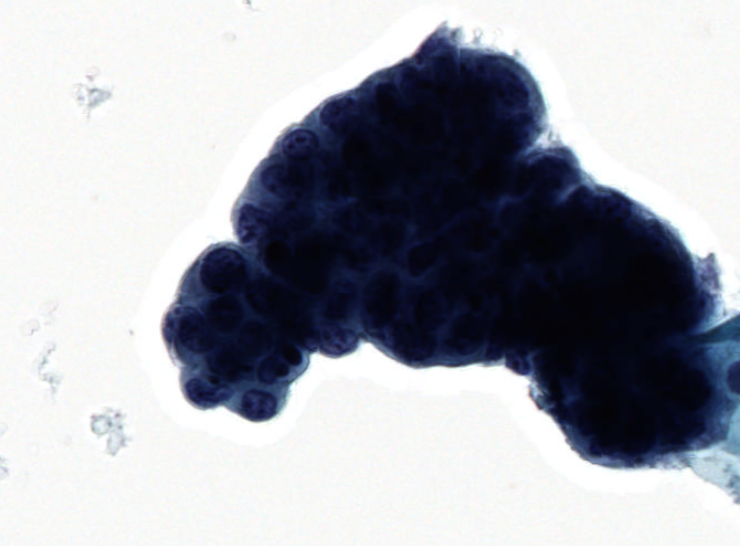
Cervical Pap test under the microscope.
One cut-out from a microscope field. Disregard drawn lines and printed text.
Finding: atypical endocervical cells, favor neoplastic
Category: epithelial cell abnormality, glandular